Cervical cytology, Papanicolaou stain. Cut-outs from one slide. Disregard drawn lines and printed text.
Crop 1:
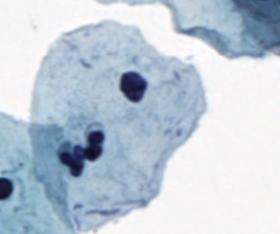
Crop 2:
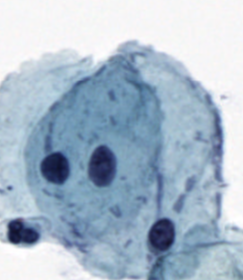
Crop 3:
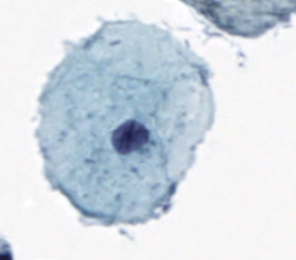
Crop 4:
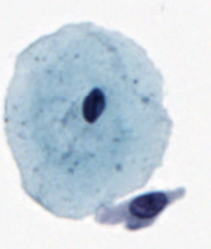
Crop 1: superficial squamous cell(s)
Crop 2: intermediate squamous cell(s)
Crop 3: intermediate squamous cell(s)
Crop 4: superficial squamous cell(s)